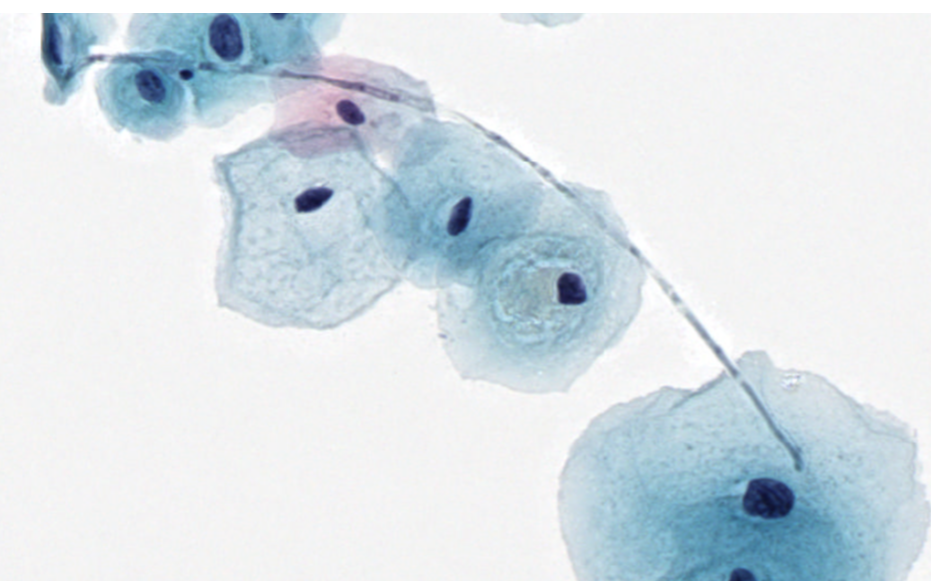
Papanicolaou-stained cervical cytology.
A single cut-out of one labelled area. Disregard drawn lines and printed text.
Fungal organisms morphologically consistent with Candida spp.